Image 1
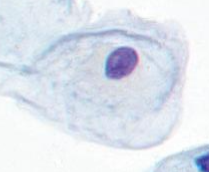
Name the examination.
Cervical Pap test under the microscope.
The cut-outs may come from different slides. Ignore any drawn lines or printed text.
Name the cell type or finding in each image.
Atypical squamous cells of undetermined significance (ASC-US). Category: epithelial cell abnormality, squamous.
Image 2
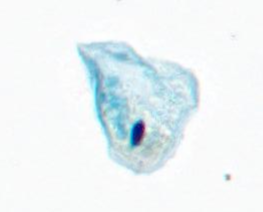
Read as superficial squamous cell(s).
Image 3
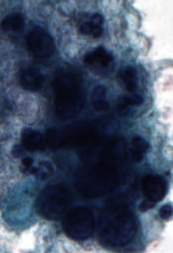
Adenocarcinoma, NOS.
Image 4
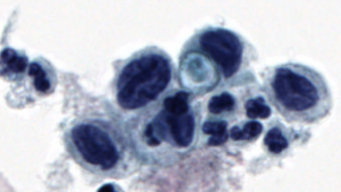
HSIL. Category: epithelial cell abnormality, squamous.